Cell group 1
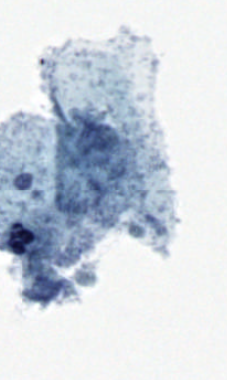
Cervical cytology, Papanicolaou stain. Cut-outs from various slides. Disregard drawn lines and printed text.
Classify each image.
Shift in flora suggestive of bacterial vaginosis. Category: organism.
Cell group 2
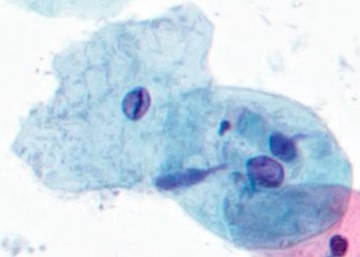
The finding here is intermediate squamous cell(s).
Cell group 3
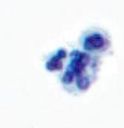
The finding here is neutrophil(s).
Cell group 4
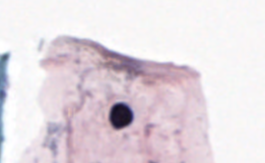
Seen here: superficial squamous cell(s) (category: normal cellular component).
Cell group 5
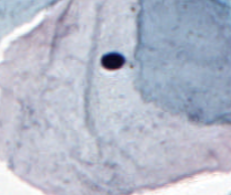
The finding here is superficial squamous cell(s).
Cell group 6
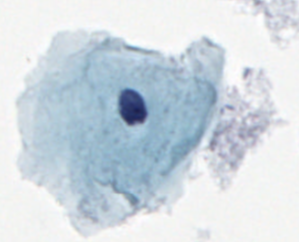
Read as superficial squamous cell(s).
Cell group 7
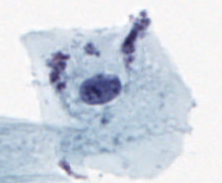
Read as intermediate squamous cell(s).
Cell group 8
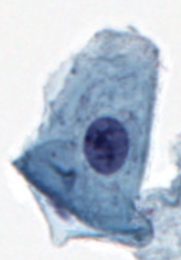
The finding here is atypical squamous cells of undetermined significance (ASC-US).